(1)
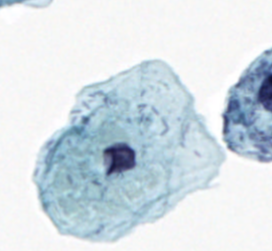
Papanicolaou-stained cervical cytology.
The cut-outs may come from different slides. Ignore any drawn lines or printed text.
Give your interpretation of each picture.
This shows intermediate squamous cell(s).
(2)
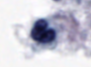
Read as neutrophil(s).
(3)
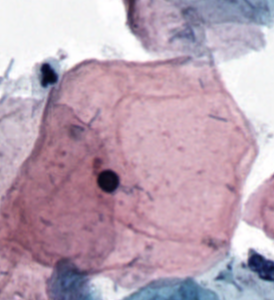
This shows superficial squamous cell(s).